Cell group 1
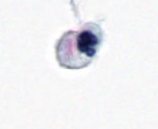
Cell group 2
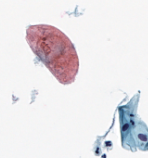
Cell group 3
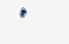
Papanicolaou-stained cervical cytology.
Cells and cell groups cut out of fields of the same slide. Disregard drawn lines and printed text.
Cell group 1: neutrophil(s)
Cell group 2: keratotic change
Cell group 3: neutrophil(s)